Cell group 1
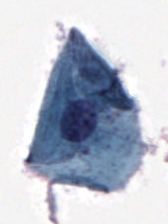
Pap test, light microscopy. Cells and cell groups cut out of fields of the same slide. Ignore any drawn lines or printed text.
Finding: intermediate squamous cell(s)
Category: normal cellular component
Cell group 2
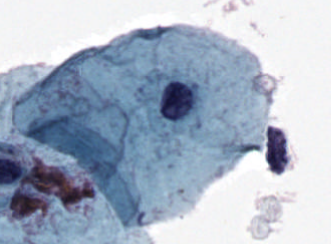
Finding: intermediate squamous cell(s)
Category: normal cellular component
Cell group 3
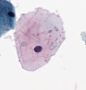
Finding: superficial squamous cell(s)
Category: normal cellular component
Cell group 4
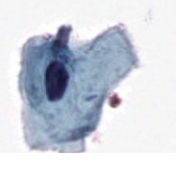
Finding: intermediate squamous cell(s)
Category: normal cellular component